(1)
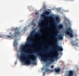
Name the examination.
Gynecologic cytology (Pap test).
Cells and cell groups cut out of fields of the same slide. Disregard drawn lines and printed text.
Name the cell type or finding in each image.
The finding here is atypical glandular cells, not otherwise specified (AGC-NOS).
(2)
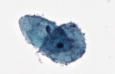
Interpretation: intermediate squamous cell(s).
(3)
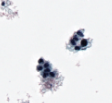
Atypical endocervical cells, NOS. Category: epithelial cell abnormality, glandular.
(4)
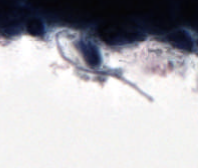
The finding here is Candida spp.